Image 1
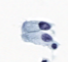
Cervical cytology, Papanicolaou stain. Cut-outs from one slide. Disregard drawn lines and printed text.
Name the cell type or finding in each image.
Read as endocervical glandular cell(s).
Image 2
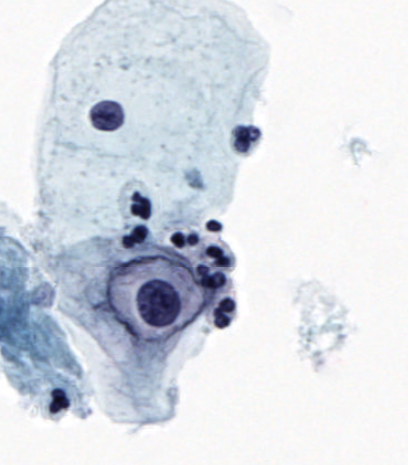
Low-grade squamous intraepithelial lesion (LSIL).
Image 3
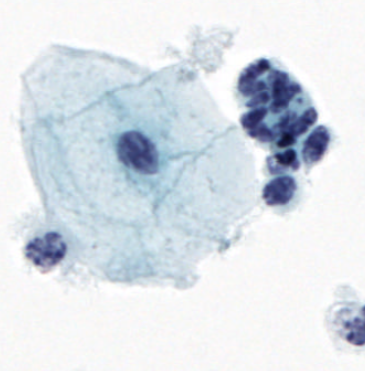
Interpretation: intermediate squamous cell(s).
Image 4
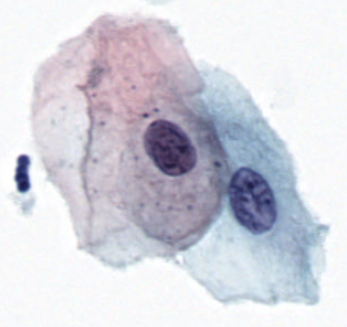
Read as ASC-US.
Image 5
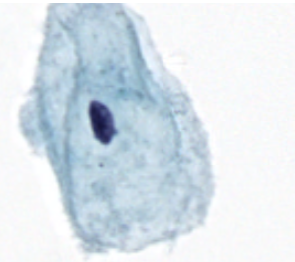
This shows intermediate squamous cell(s).
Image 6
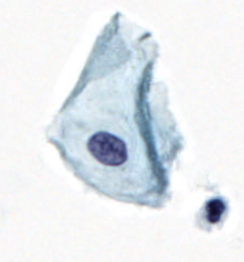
This shows intermediate squamous cell(s).